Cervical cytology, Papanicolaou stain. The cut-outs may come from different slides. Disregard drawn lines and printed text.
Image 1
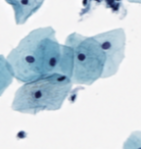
{"finding": "intermediate squamous cell(s)", "category": "normal cellular component"}
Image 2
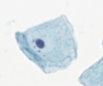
{"finding": "intermediate squamous cell(s)", "category": "normal cellular component"}